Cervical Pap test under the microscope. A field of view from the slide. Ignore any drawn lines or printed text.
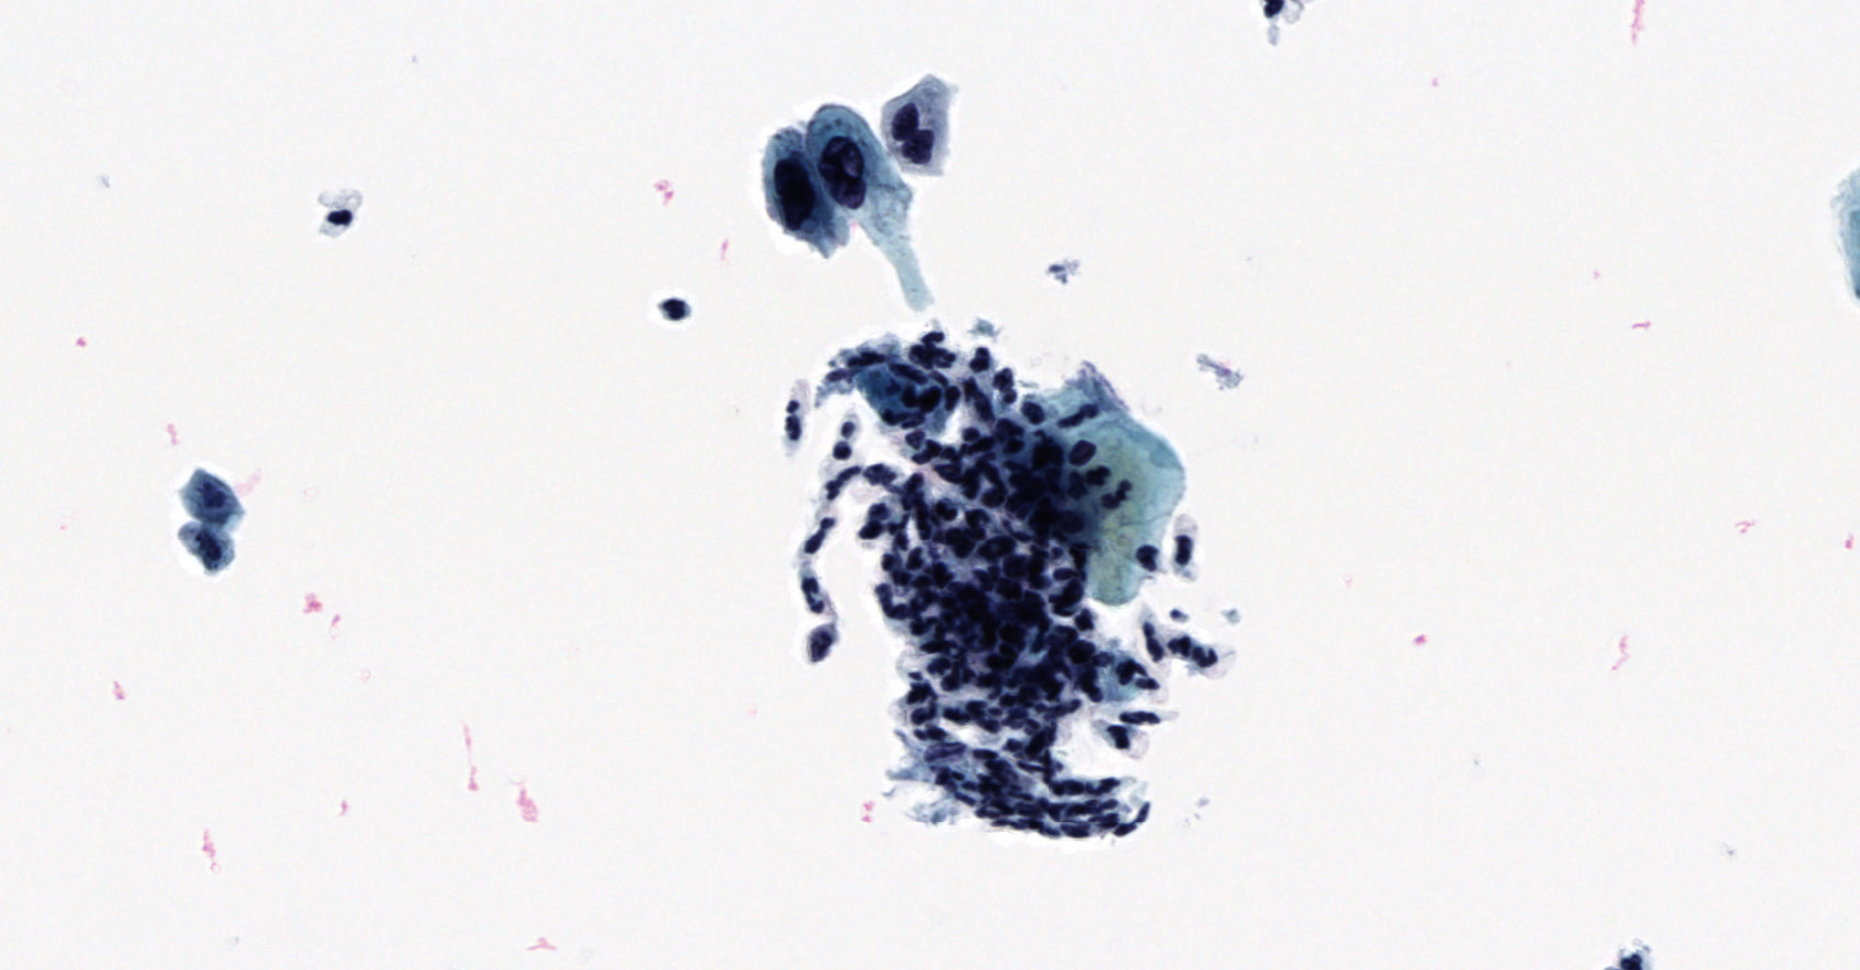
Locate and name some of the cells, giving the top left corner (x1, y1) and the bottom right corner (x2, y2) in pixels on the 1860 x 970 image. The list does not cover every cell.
- x1=699, y1=42, x2=1106, y2=261: HSIL